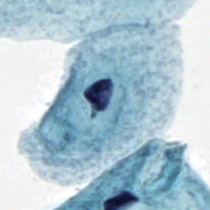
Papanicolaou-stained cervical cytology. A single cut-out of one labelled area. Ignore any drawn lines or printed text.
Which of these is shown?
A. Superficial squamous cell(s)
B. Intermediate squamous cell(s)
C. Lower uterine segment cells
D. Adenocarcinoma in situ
B. Intermediate squamous cell(s)